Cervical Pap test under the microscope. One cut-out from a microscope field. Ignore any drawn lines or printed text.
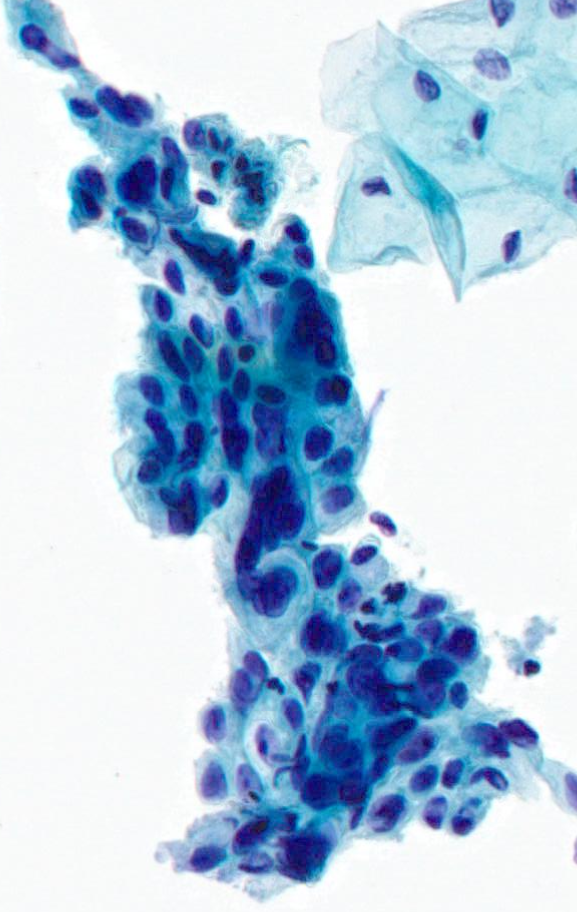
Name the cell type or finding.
High-grade squamous intraepithelial lesion (HSIL).